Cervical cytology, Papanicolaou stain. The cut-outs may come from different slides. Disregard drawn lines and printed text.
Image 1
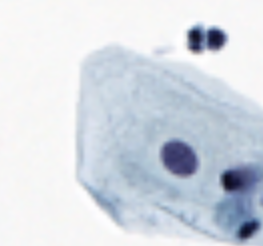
Finding: intermediate squamous cell(s)
Category: normal cellular component
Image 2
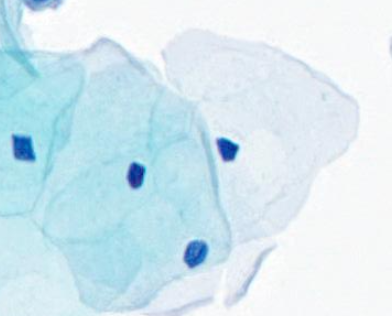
Finding: superficial squamous cell(s)
Category: normal cellular component